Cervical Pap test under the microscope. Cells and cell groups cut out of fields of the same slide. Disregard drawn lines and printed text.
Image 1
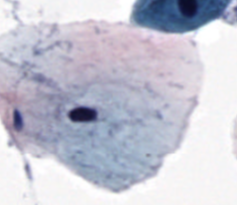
Finding: superficial squamous cell(s)
Category: normal cellular component
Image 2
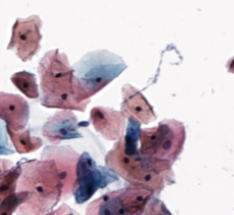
Finding: Candida spp.
Category: organism
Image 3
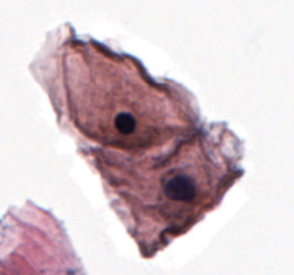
Finding: superficial squamous cell(s)
Category: normal cellular component
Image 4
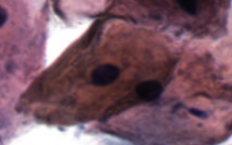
Finding: superficial squamous cell(s)
Category: normal cellular component